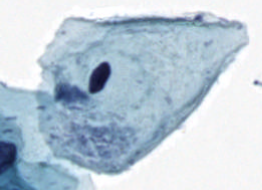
Papanicolaou-stained cervical cytology.
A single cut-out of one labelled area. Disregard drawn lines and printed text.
Finding: superficial squamous cell(s)
Category: normal cellular component